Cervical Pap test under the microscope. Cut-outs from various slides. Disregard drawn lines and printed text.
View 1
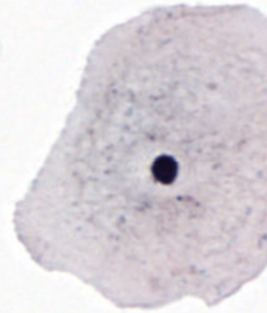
Read as superficial squamous cell(s).
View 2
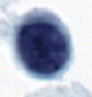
Seen here: HSIL (category: epithelial cell abnormality, squamous).
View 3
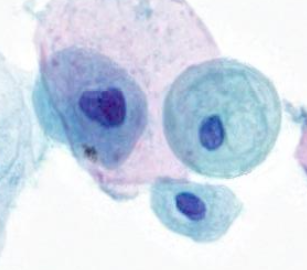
Intermediate squamous cell(s). Category: normal cellular component.
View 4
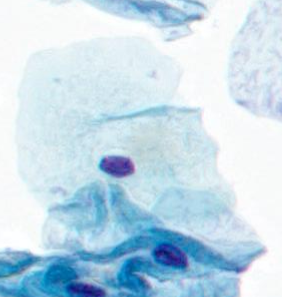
Low-grade squamous intraepithelial lesion (LSIL). Category: epithelial cell abnormality, squamous.
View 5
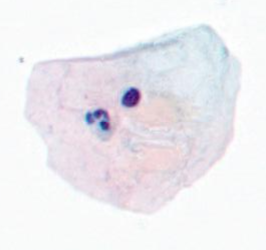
Superficial squamous cell(s).
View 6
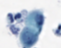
Read as squamous metaplasia.